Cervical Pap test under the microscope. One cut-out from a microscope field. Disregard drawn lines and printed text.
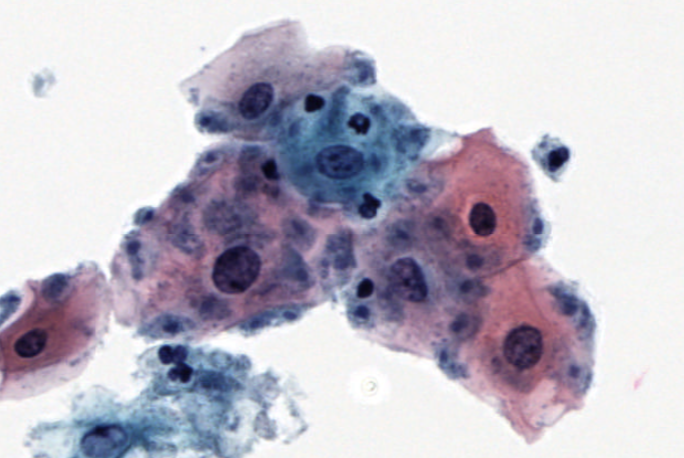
{"finding": "squamous cell(s) with repair", "category": "non-neoplastic finding"}